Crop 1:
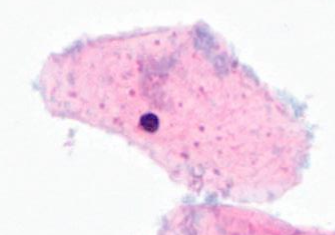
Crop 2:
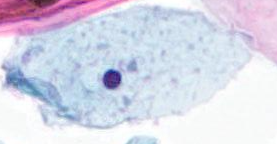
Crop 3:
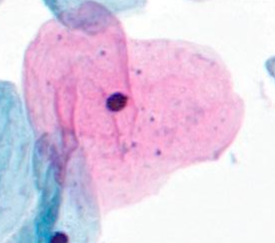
Gynecologic cytology (Pap test).
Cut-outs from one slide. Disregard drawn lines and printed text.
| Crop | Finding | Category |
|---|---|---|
| 1 | shift in flora suggestive of bacterial vaginosis | organism |
| 2 | superficial squamous cell(s) | normal cellular component |
| 3 | superficial squamous cell(s) | normal cellular component |